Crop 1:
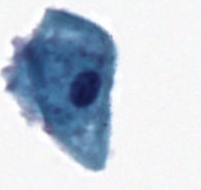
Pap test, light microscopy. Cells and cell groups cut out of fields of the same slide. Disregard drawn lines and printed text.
This shows Gardnerella vaginalis (shift in flora suggestive of bacterial vaginosis).
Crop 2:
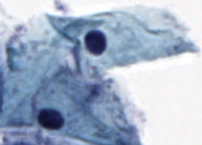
This shows intermediate squamous cell(s).
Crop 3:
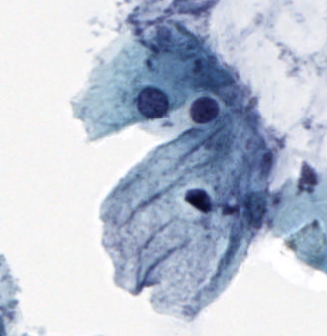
This shows intermediate squamous cell(s).
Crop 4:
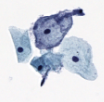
Gardnerella vaginalis (shift in flora suggestive of bacterial vaginosis).
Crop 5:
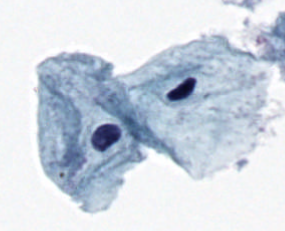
Intermediate squamous cell(s). Category: normal cellular component.